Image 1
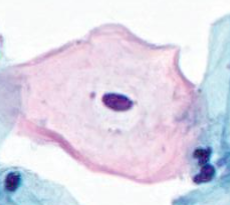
Pap test, light microscopy.
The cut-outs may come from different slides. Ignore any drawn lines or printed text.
Finding: superficial squamous cell(s)
Category: normal cellular component
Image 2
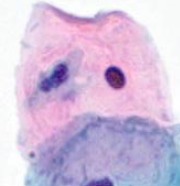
Finding: superficial squamous cell(s)
Category: normal cellular component
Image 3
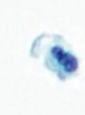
Finding: neutrophil(s)
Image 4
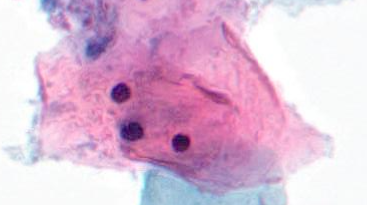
Finding: superficial squamous cell(s)
Category: normal cellular component